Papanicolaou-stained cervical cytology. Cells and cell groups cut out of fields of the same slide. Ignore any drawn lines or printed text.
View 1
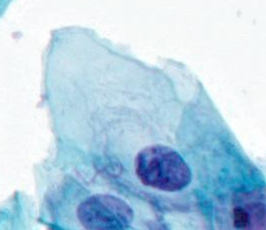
This shows ASC-US.
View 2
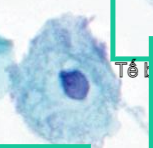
Gardnerella vaginalis (shift in flora suggestive of bacterial vaginosis). Category: organism.
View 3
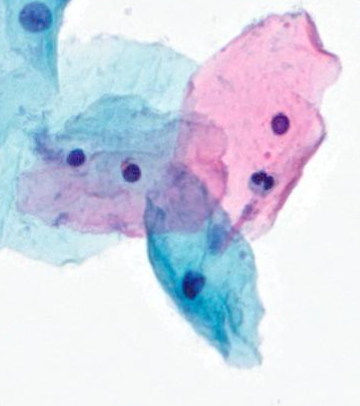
Superficial squamous cell(s).
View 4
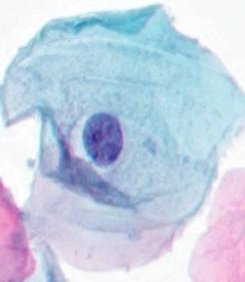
Read as intermediate squamous cell(s).
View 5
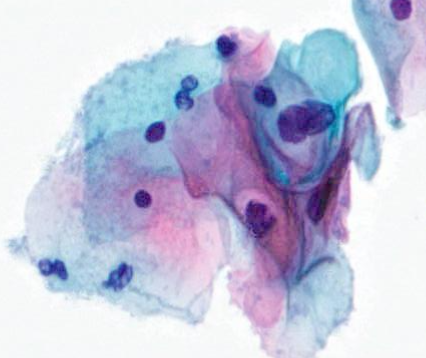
ASC-US. Category: epithelial cell abnormality, squamous.
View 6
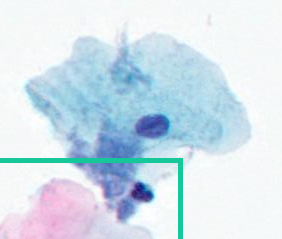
This shows intermediate squamous cell(s).